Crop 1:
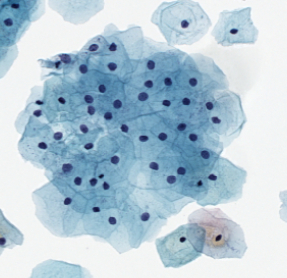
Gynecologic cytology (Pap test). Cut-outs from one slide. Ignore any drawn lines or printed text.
The finding here is intermediate squamous cell(s).
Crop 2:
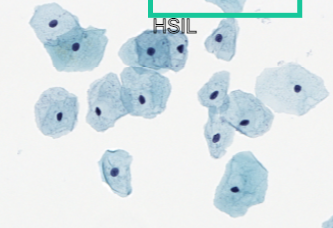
The finding here is intermediate squamous cell(s).
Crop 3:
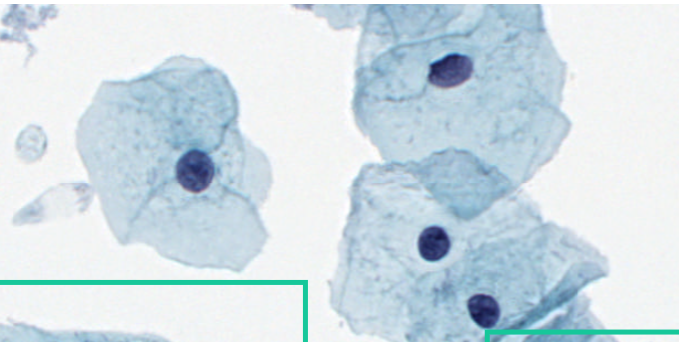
This shows intermediate squamous cell(s).